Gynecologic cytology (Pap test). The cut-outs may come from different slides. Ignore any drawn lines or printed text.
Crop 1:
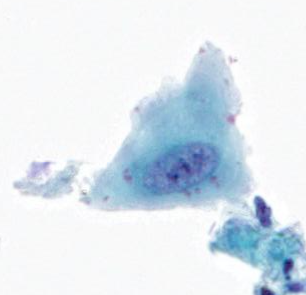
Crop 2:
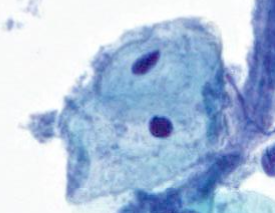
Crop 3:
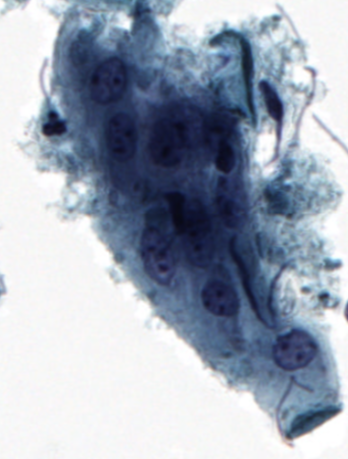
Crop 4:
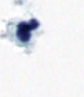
Crop 1: squamous cell(s) with repair
Crop 2: Gardnerella vaginalis
Crop 3: endocervical cell(s)
Crop 4: neutrophil(s)